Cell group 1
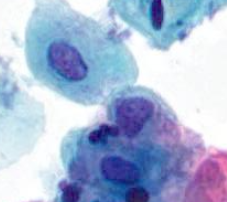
Cervical Pap test under the microscope.
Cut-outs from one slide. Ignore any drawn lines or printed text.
{"finding": "ASC-H", "category": "epithelial cell abnormality, squamous"}
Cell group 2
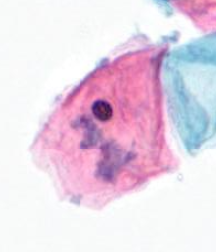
{"finding": "superficial squamous cell(s)", "category": "normal cellular component"}
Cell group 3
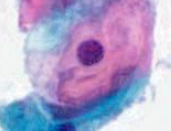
{"finding": "superficial squamous cell(s)", "category": "normal cellular component"}
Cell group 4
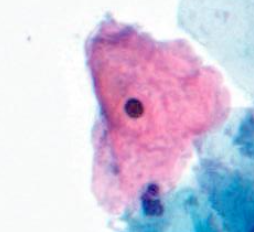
{"finding": "superficial squamous cell(s)", "category": "normal cellular component"}
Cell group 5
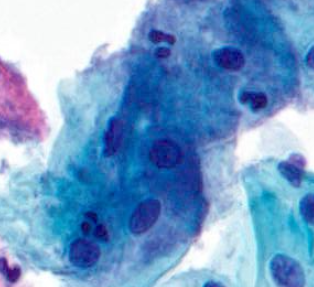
{"finding": "Gardnerella vaginalis", "category": "organism"}
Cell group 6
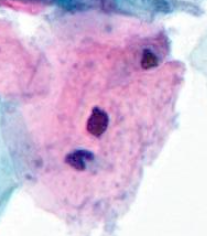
{"finding": "Gardnerella vaginalis", "category": "organism"}